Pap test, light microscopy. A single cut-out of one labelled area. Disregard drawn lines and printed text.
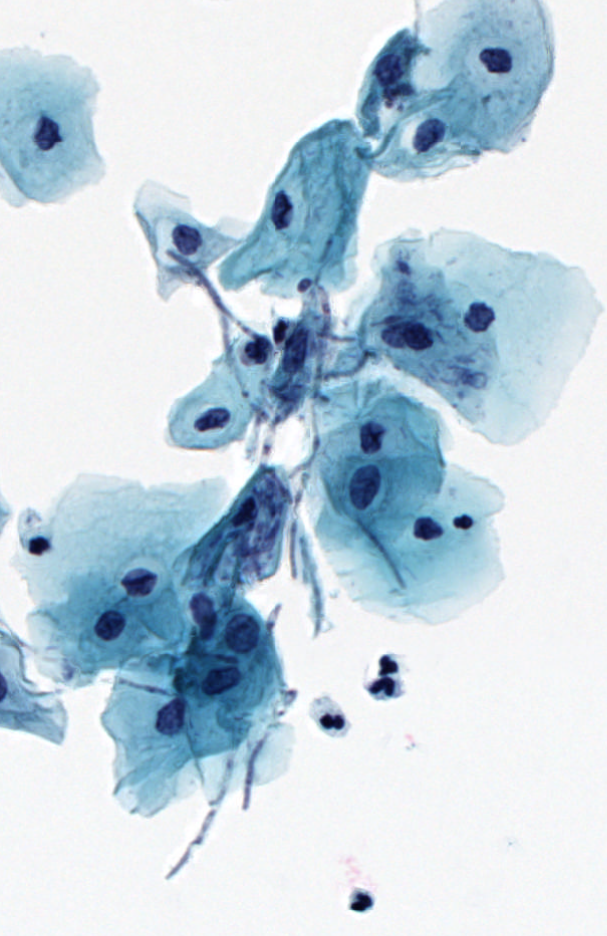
Finding: Candida spp.
Category: organism